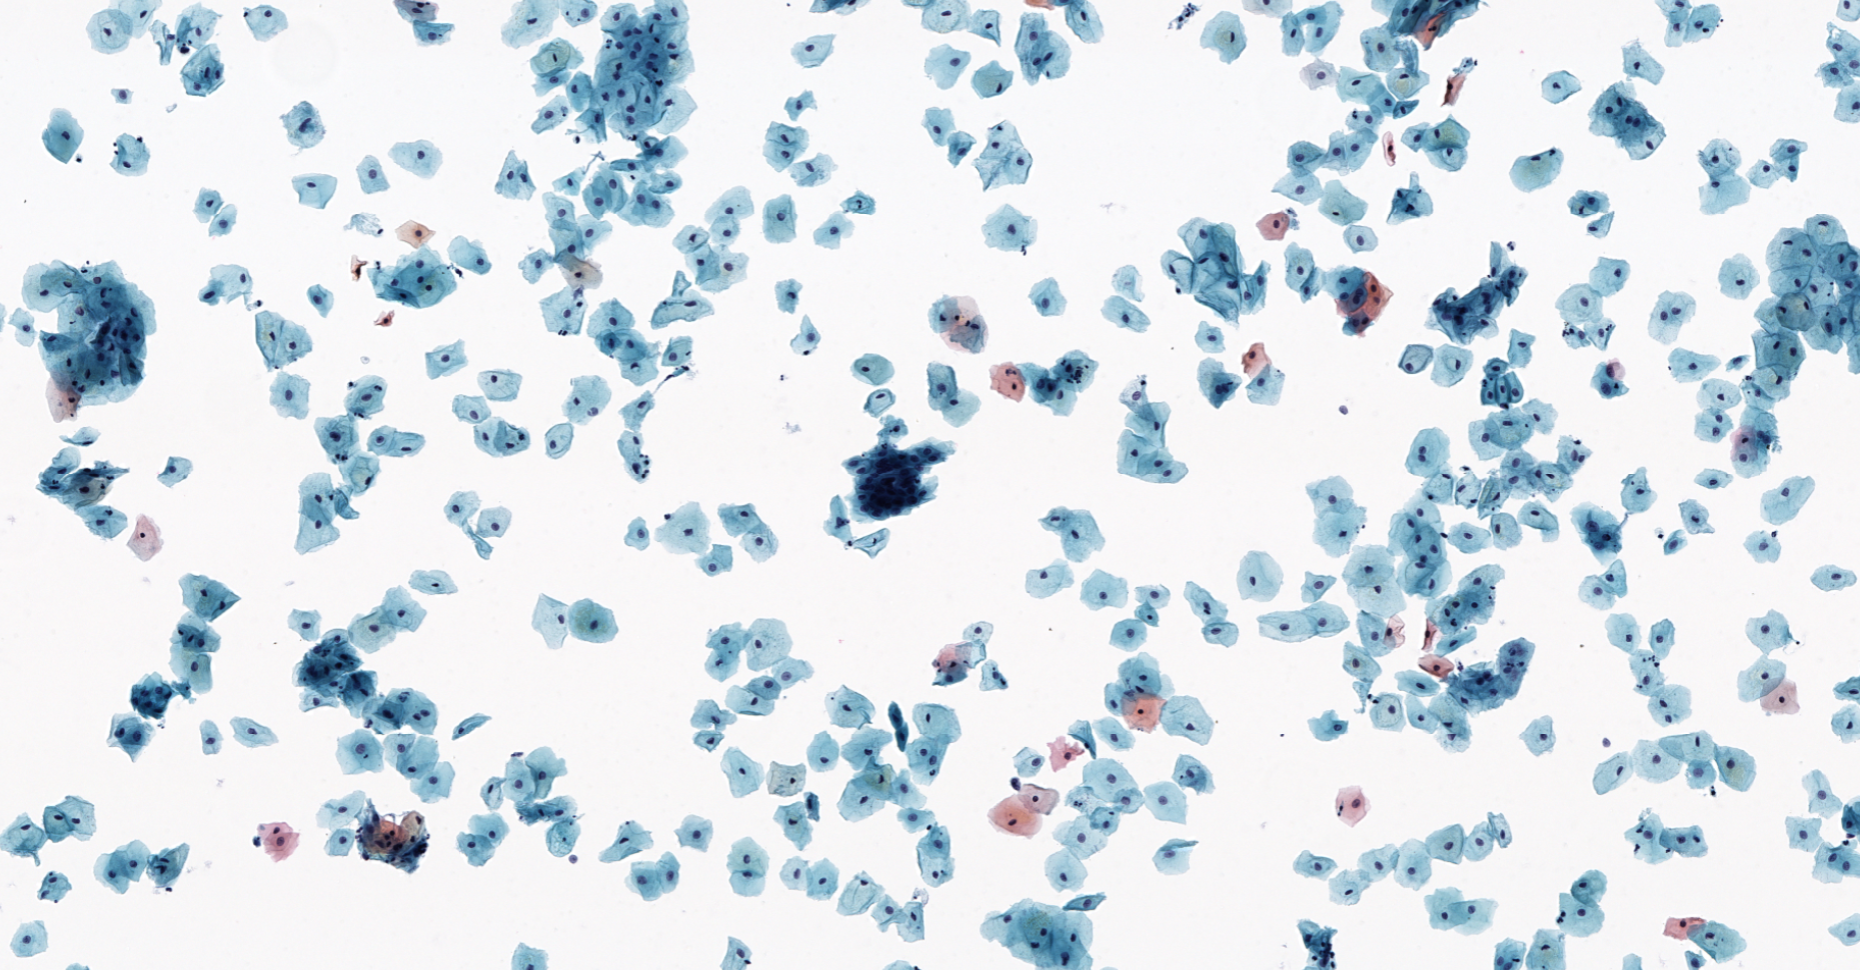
Gynecologic cytology (Pap test).
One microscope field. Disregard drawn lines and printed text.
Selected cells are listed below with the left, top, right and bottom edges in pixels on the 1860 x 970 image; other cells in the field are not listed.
HSIL at left=819, top=427, right=964, bottom=539